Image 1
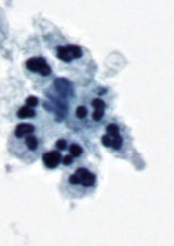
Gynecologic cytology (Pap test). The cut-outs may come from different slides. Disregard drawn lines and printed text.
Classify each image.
Read as polymorphonuclear neutrophil(s).
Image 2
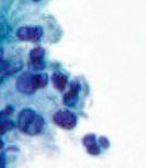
This shows polymorphonuclear neutrophil(s).
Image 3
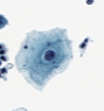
Read as intermediate squamous cell(s).
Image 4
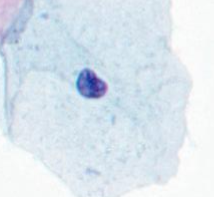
This shows intermediate squamous cell(s).
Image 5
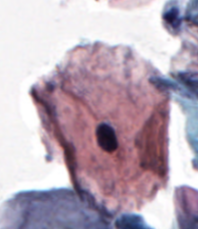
Superficial squamous cell(s). Category: normal cellular component.
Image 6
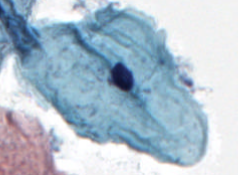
This shows intermediate squamous cell(s).
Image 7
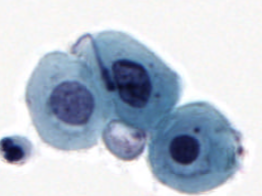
Parabasal cell(s).
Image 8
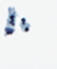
Read as polymorphonuclear neutrophil(s).